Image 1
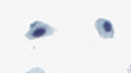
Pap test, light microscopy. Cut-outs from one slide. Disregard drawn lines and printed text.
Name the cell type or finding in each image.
Low-grade squamous intraepithelial lesion (LSIL).
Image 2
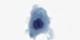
Low-grade squamous intraepithelial lesion (LSIL).
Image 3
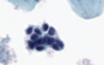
Read as high-grade squamous intraepithelial lesion (HSIL).
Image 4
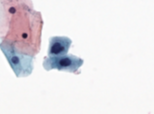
The finding here is low-grade squamous intraepithelial lesion (LSIL).
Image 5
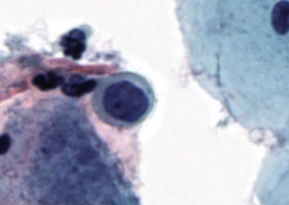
The finding here is high-grade squamous intraepithelial lesion (HSIL).
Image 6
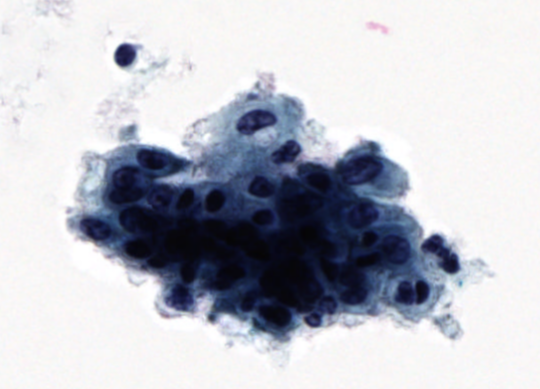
This shows endocervical cells with repair.